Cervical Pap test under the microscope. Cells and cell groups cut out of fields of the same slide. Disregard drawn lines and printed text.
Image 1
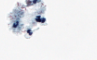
The finding here is neutrophil(s).
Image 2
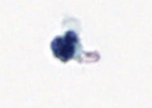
Interpretation: neutrophil(s).